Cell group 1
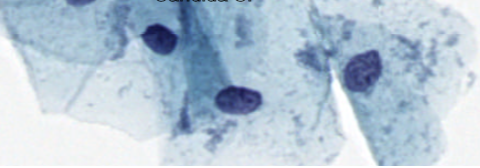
Cervical Pap test under the microscope.
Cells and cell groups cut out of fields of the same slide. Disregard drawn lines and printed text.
Intermediate squamous cell(s). Category: normal cellular component.
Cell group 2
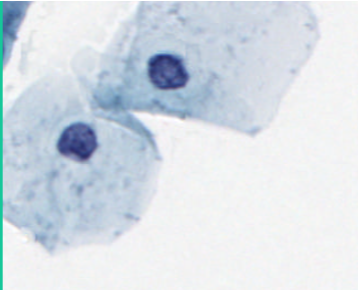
Intermediate squamous cell(s). Category: normal cellular component.
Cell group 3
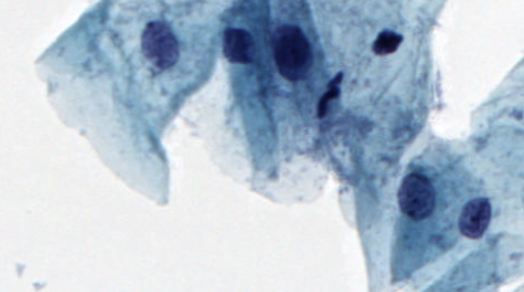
Intermediate squamous cell(s). Category: normal cellular component.
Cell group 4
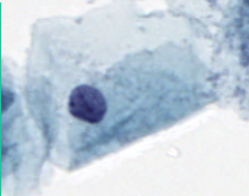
Superficial squamous cell(s). Category: normal cellular component.
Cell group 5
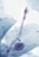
Fungal organisms morphologically consistent with Candida spp. Category: organism.
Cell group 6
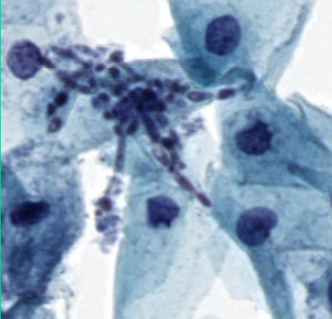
Seen here: fungal organisms morphologically consistent with Candida spp. (category: organism).
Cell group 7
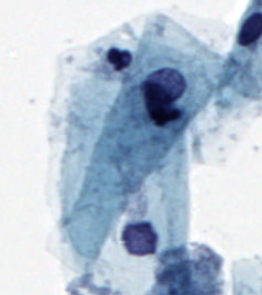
Intermediate squamous cell(s).
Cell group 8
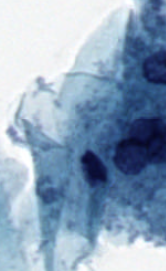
Intermediate squamous cell(s).